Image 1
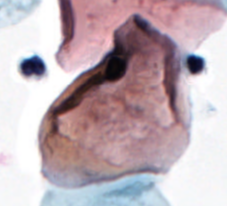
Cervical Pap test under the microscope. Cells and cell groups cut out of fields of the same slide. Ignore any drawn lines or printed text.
The finding here is superficial squamous cell(s).
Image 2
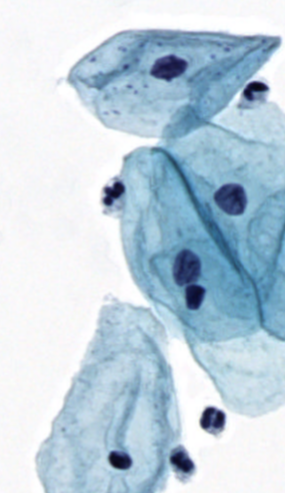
This shows intermediate squamous cell(s).
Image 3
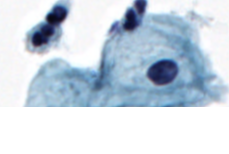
Intermediate squamous cell(s).